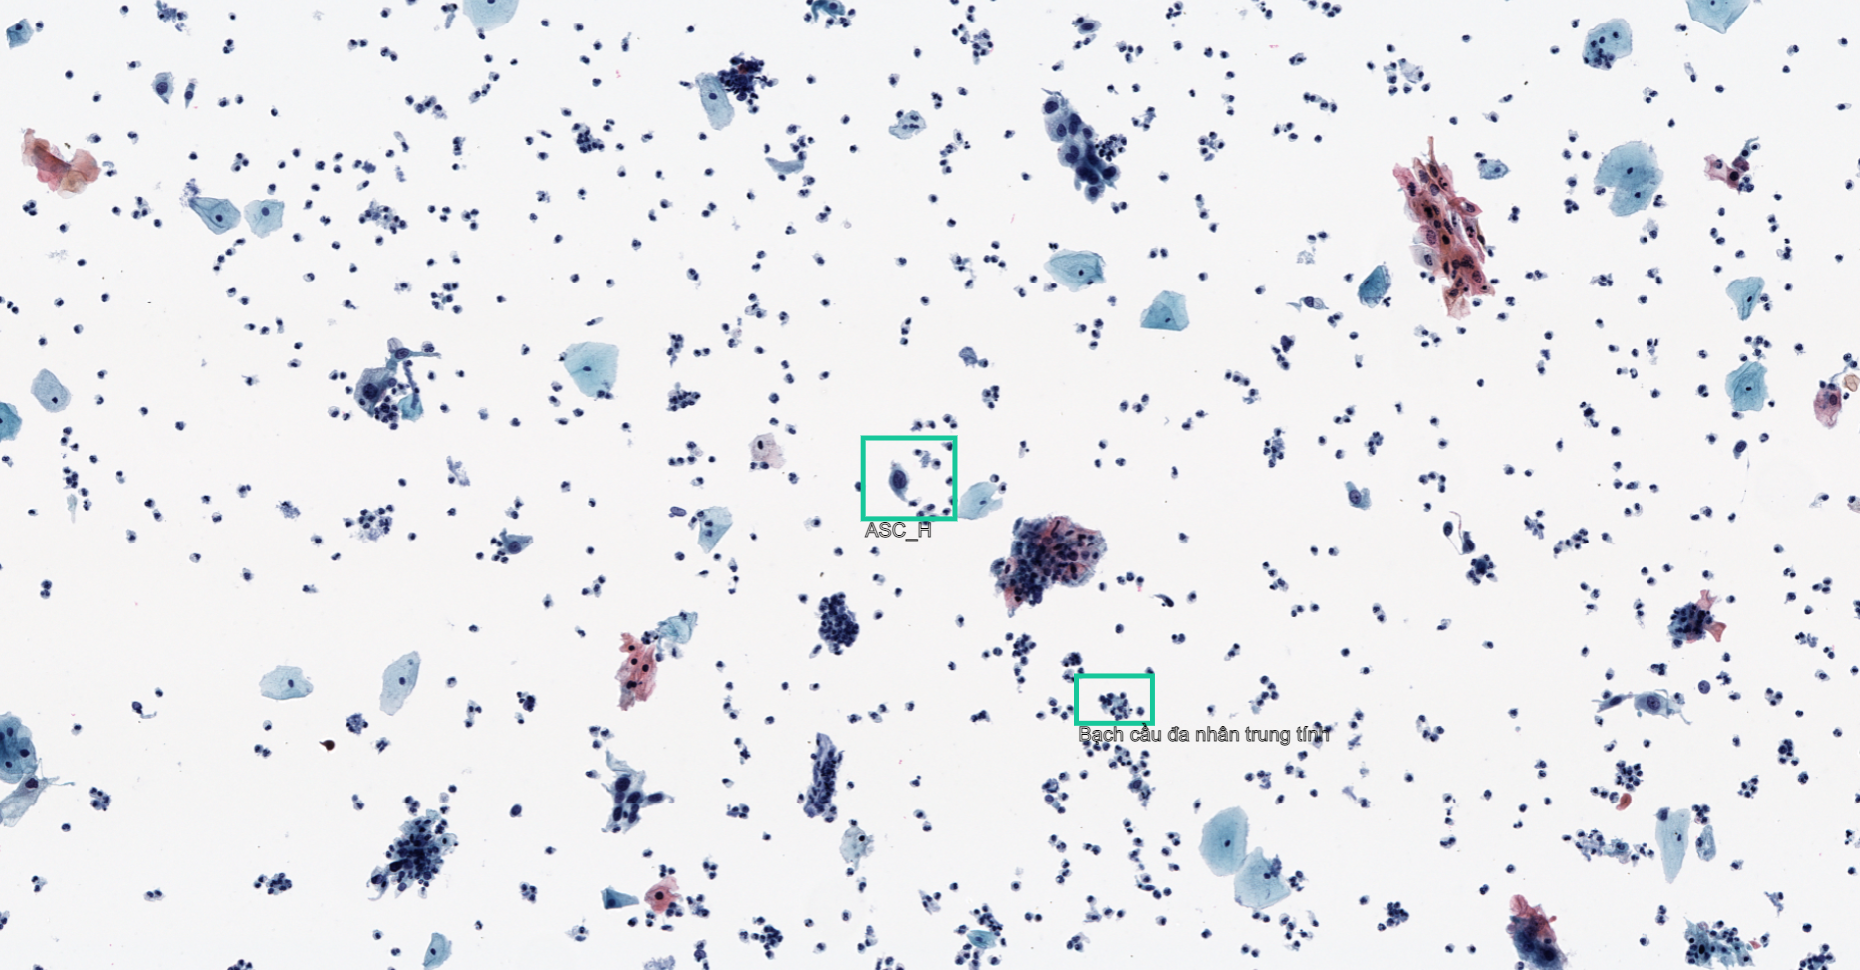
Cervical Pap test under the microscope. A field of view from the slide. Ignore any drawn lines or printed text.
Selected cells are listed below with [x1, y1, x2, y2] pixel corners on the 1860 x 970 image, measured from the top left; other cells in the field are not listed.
1. Neutrophil(s): [647, 374, 729, 417]
2. Neutrophil(s): [1050, 294, 1145, 362]
3. Neutrophil(s): [1077, 676, 1152, 723]